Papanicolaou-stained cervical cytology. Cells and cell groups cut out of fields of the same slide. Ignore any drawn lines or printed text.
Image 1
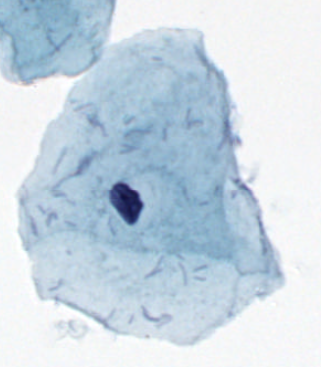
Finding: intermediate squamous cell(s)
Category: normal cellular component
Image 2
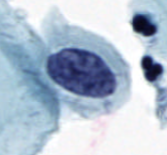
Finding: atypical squamous cells, cannot exclude HSIL (ASC-H)
Category: epithelial cell abnormality, squamous
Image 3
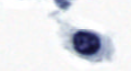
Finding: squamous metaplasia
Category: non-neoplastic finding
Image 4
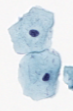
Finding: intermediate squamous cell(s)
Category: normal cellular component